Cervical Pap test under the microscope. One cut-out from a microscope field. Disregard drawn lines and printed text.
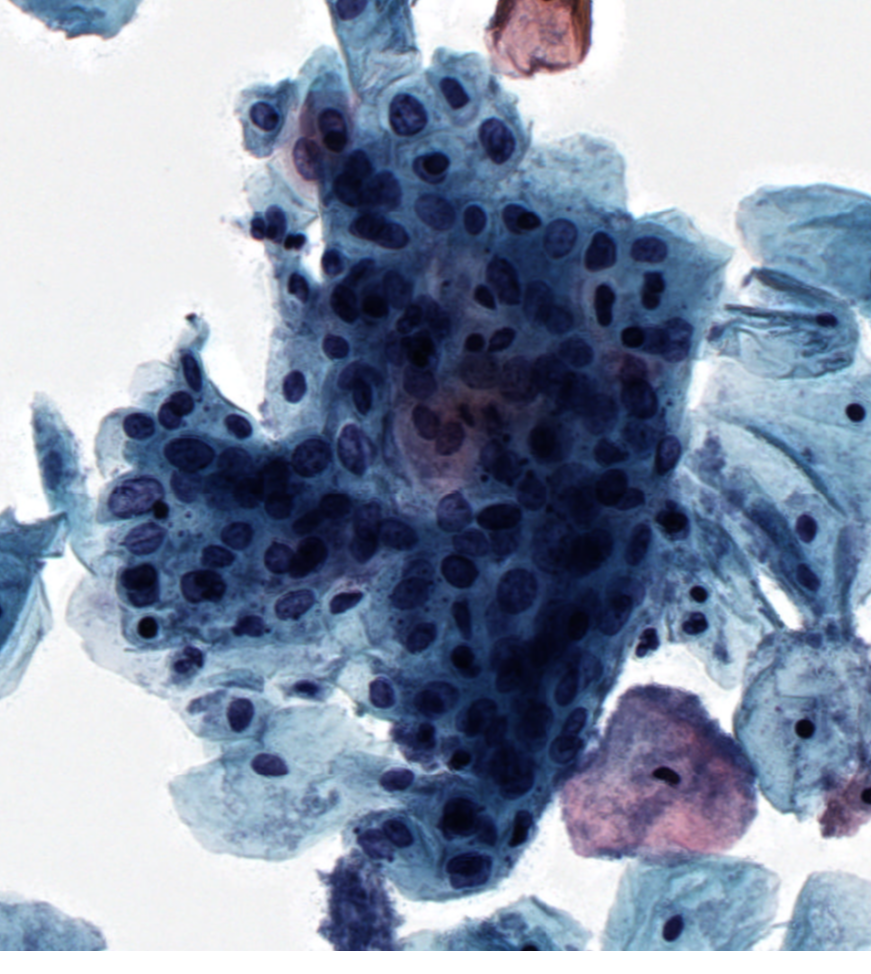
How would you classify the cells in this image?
Endocervical cell(s). Category: normal cellular component.